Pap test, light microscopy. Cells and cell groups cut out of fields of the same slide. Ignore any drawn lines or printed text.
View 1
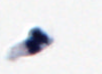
Finding: polymorphonuclear neutrophil(s)
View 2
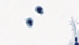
Finding: polymorphonuclear neutrophil(s)
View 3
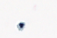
Finding: polymorphonuclear neutrophil(s)
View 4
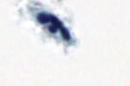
Finding: polymorphonuclear neutrophil(s)